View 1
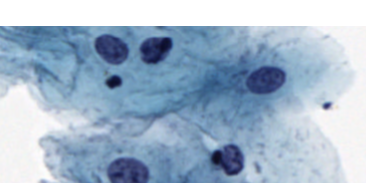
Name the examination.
Cervical cytology, Papanicolaou stain.
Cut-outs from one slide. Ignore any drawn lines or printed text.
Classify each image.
Seen here: intermediate squamous cell(s) (category: normal cellular component).
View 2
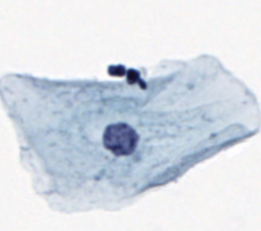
Intermediate squamous cell(s). Category: normal cellular component.
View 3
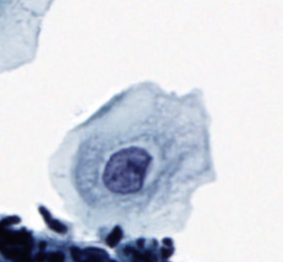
Read as atypical squamous cells of undetermined significance (ASC-US).
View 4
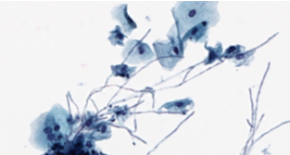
This shows Candida spp.
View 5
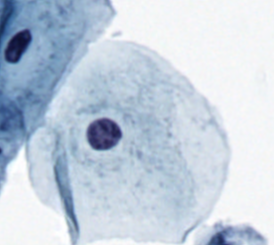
Read as intermediate squamous cell(s).
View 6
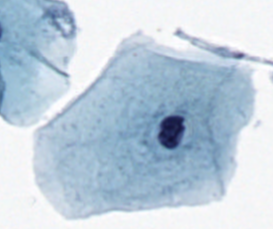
This shows intermediate squamous cell(s).